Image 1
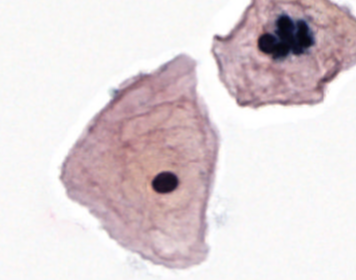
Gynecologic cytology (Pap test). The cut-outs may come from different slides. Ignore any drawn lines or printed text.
{"finding": "superficial squamous cell(s)", "category": "normal cellular component"}
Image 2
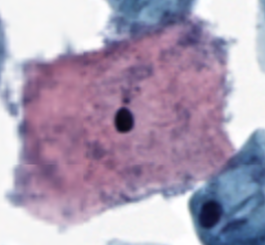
{"finding": "superficial squamous cell(s)", "category": "normal cellular component"}
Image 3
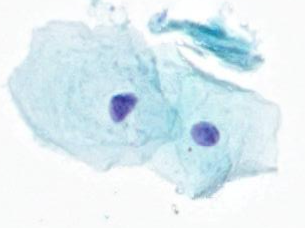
{"finding": "intermediate squamous cell(s)", "category": "normal cellular component"}
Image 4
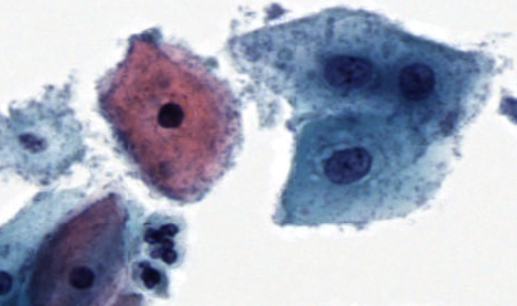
{"finding": "Gardnerella vaginalis", "category": "organism"}